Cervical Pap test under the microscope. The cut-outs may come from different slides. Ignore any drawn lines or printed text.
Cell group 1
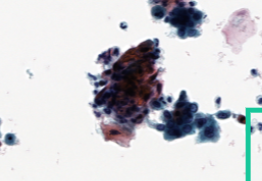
Seen here: squamous cell carcinoma (SCC) (category: epithelial cell abnormality, squamous).
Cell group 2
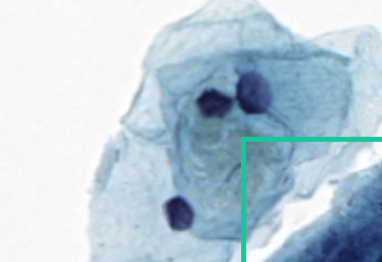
Interpretation: intermediate squamous cell(s).
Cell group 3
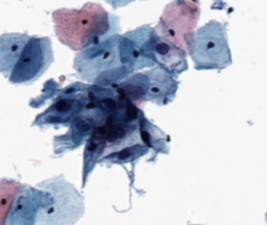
Read as ASC-US.